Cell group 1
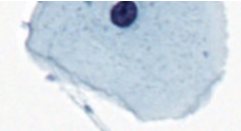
Cervical Pap test under the microscope.
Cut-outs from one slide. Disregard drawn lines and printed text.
{"finding": "intermediate squamous cell(s)", "category": "normal cellular component"}
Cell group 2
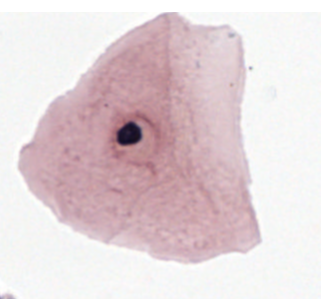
{"finding": "superficial squamous cell(s)", "category": "normal cellular component"}
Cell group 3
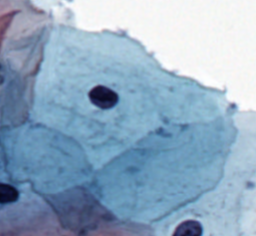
{"finding": "superficial squamous cell(s)", "category": "normal cellular component"}
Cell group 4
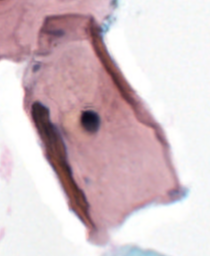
{"finding": "superficial squamous cell(s)", "category": "normal cellular component"}